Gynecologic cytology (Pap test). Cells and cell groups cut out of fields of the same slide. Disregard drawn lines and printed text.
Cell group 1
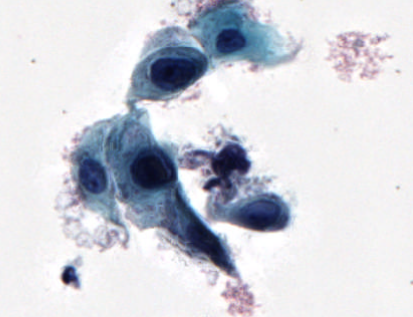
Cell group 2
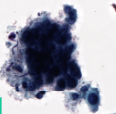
Cell group 1: high-grade squamous intraepithelial lesion (HSIL)
Cell group 2: atypical squamous cells, cannot exclude HSIL (ASC-H)